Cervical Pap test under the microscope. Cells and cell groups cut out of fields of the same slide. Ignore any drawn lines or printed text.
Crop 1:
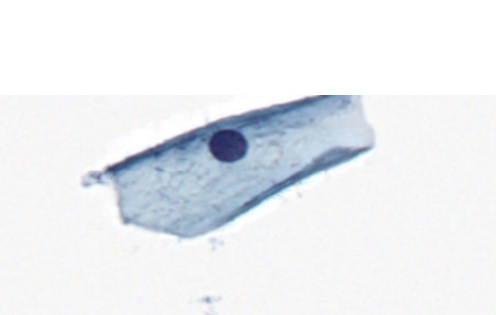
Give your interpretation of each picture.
Seen here: intermediate squamous cell(s) (category: normal cellular component).
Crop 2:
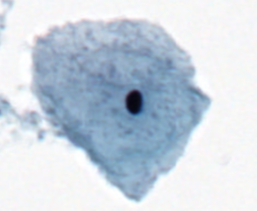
Superficial squamous cell(s). Category: normal cellular component.
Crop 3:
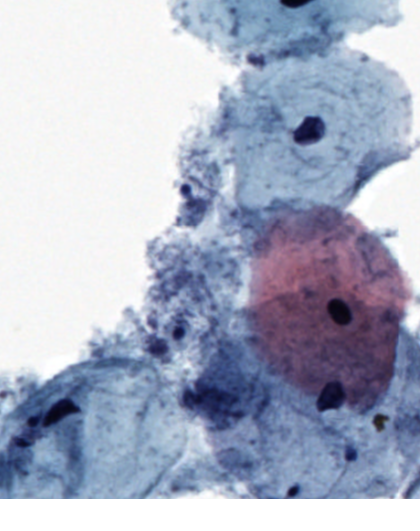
The finding here is Gardnerella vaginalis.